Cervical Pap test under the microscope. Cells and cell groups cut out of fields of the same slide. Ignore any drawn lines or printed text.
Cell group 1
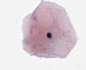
Interpretation: superficial squamous cell(s).
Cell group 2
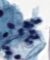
This shows polymorphonuclear neutrophil(s).
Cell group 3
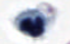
Interpretation: polymorphonuclear neutrophil(s).
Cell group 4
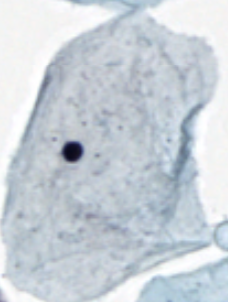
This shows superficial squamous cell(s).
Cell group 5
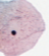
Read as superficial squamous cell(s).